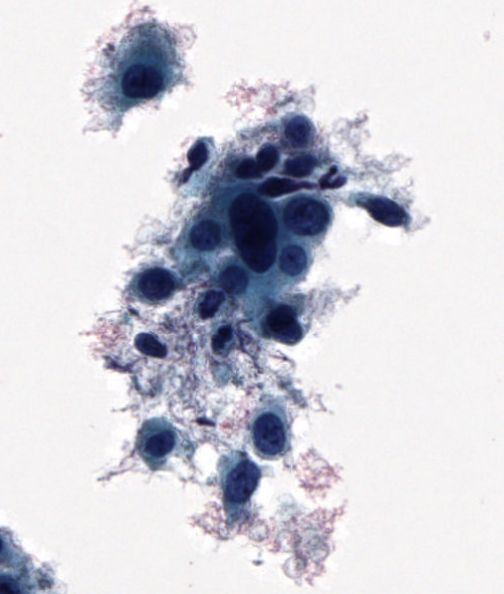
Gynecologic cytology (Pap test).
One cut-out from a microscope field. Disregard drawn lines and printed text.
Squamous cell carcinoma (SCC).